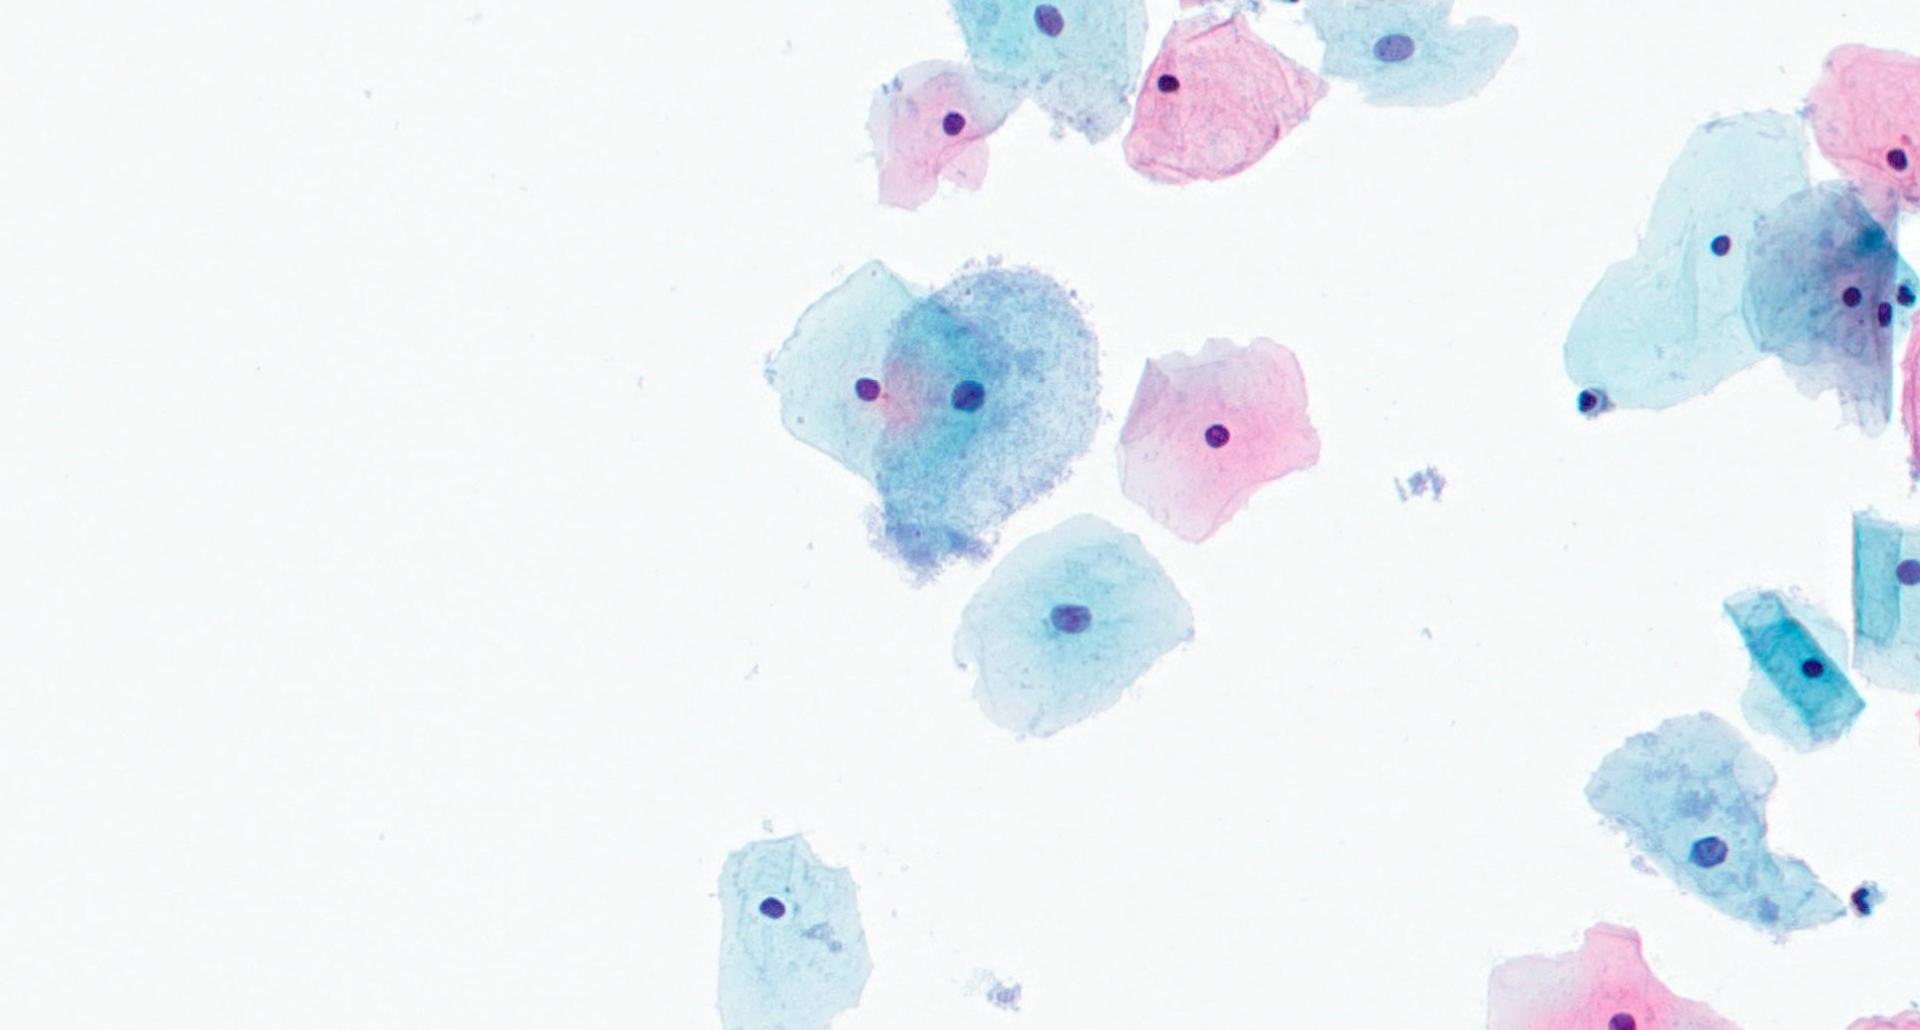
Cervical cytology, Papanicolaou stain.
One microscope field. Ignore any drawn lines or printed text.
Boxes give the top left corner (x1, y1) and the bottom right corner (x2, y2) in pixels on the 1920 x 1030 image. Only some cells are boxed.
- x1=656, y1=814, x2=882, y2=1030: superficial squamous cell(s)
- x1=832, y1=22, x2=1072, y2=216: superficial squamous cell(s)
- x1=862, y1=261, x2=1220, y2=744: intermediate squamous cell(s)
- x1=1103, y1=4, x2=1340, y2=223: superficial squamous cell(s)
- x1=1105, y1=295, x2=1347, y2=552: superficial squamous cell(s)
- x1=1554, y1=672, x2=1884, y2=972: intermediate squamous cell(s)
- x1=1566, y1=99, x2=1848, y2=442: superficial squamous cell(s)